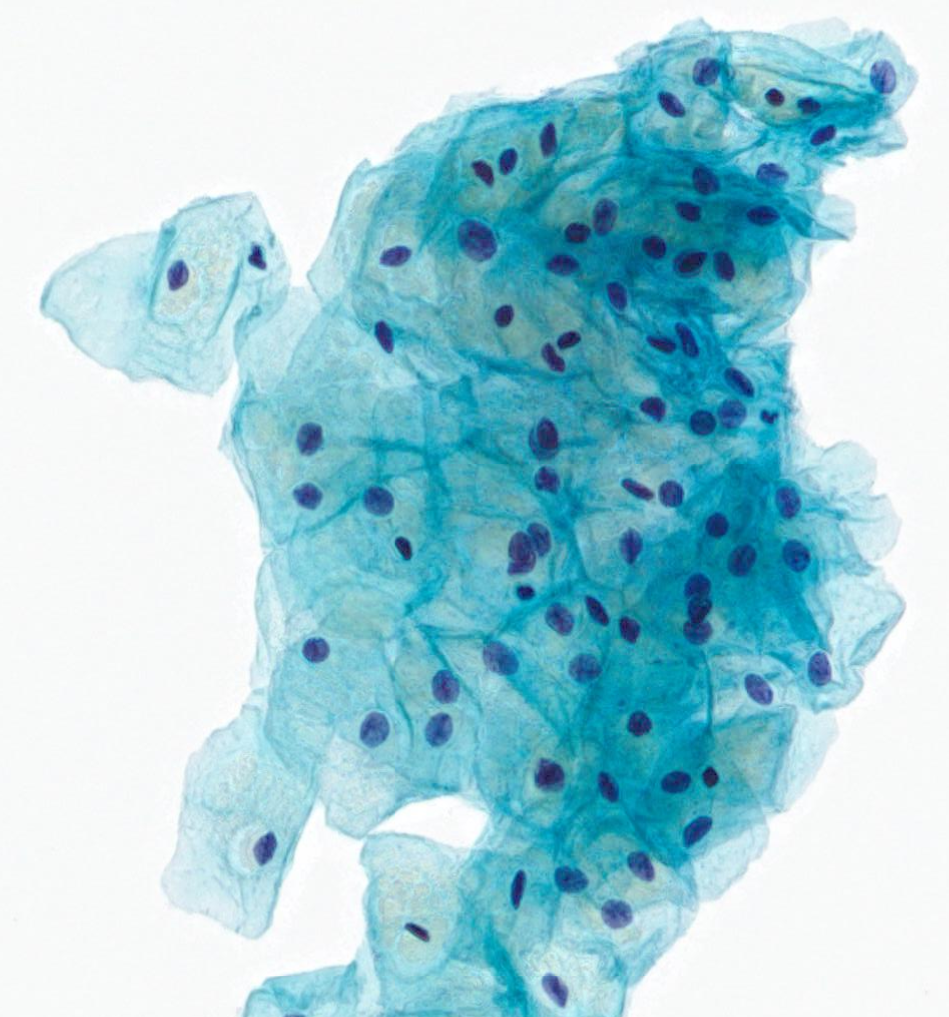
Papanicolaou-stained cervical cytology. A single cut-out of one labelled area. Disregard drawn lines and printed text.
Seen here: intermediate squamous cell(s) (category: normal cellular component).